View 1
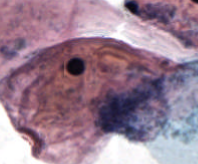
Pap test, light microscopy.
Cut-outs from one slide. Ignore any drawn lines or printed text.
Superficial squamous cell(s).
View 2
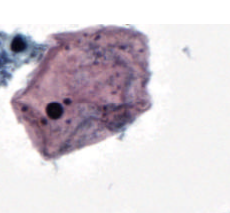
Seen here: superficial squamous cell(s) (category: normal cellular component).
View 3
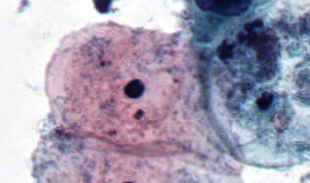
Read as superficial squamous cell(s).
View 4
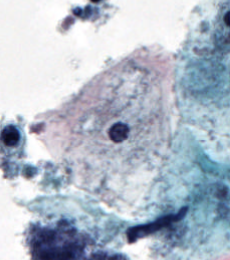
This shows superficial squamous cell(s).
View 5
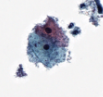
This shows superficial squamous cell(s).